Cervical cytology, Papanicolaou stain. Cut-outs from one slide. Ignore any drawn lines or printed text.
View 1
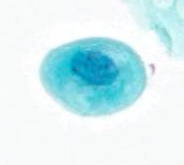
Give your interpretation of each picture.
Squamous metaplasia. Category: non-neoplastic finding.
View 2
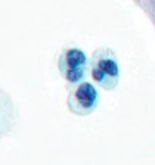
The finding here is polymorphonuclear neutrophil(s).
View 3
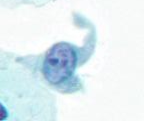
Squamous metaplasia.
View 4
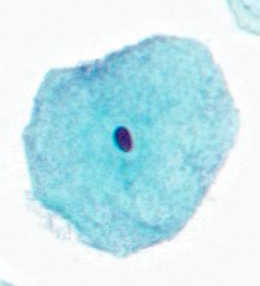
Interpretation: superficial squamous cell(s).
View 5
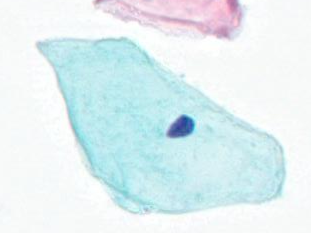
This shows superficial squamous cell(s).